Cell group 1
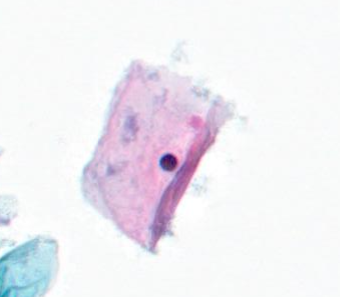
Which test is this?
Papanicolaou-stained cervical cytology.
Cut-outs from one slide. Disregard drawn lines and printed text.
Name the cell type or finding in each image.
This shows superficial squamous cell(s).
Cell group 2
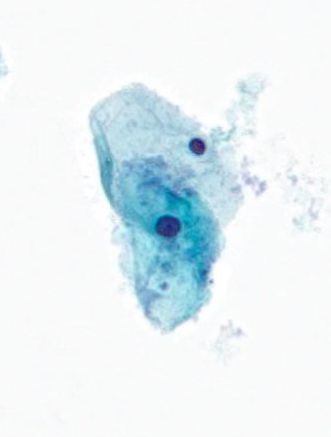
Superficial squamous cell(s).
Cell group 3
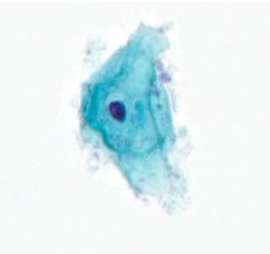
Superficial squamous cell(s). Category: normal cellular component.
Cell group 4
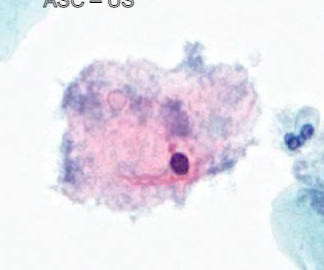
This shows superficial squamous cell(s).
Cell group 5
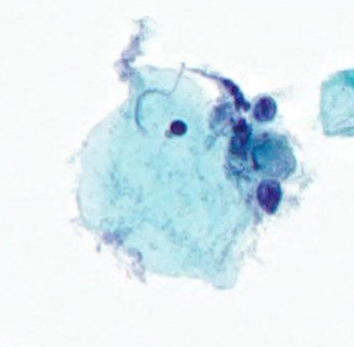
The finding here is superficial squamous cell(s).
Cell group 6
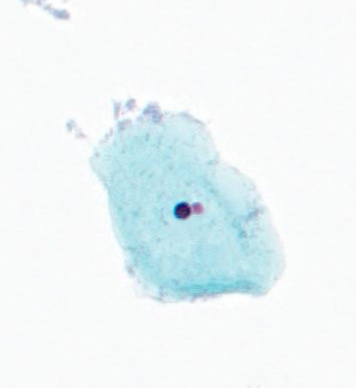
This shows superficial squamous cell(s).
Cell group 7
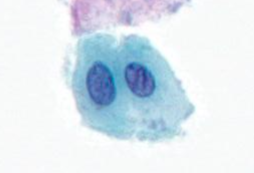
Interpretation: squamous metaplasia.
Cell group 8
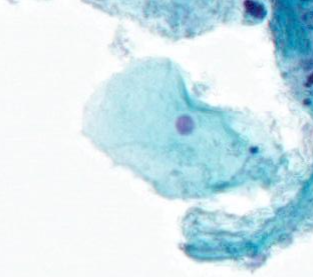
Interpretation: superficial squamous cell(s).